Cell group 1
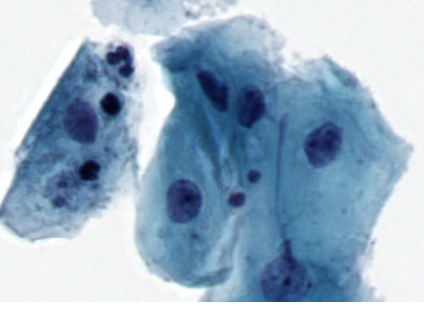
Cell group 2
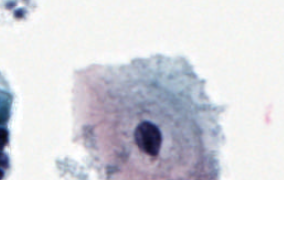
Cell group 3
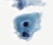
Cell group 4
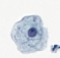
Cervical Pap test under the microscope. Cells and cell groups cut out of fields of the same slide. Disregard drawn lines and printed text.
Cell group 1: intermediate squamous cell(s)
Cell group 2: Gardnerella vaginalis
Cell group 3: squamous cell(s) with repair
Cell group 4: squamous metaplasia